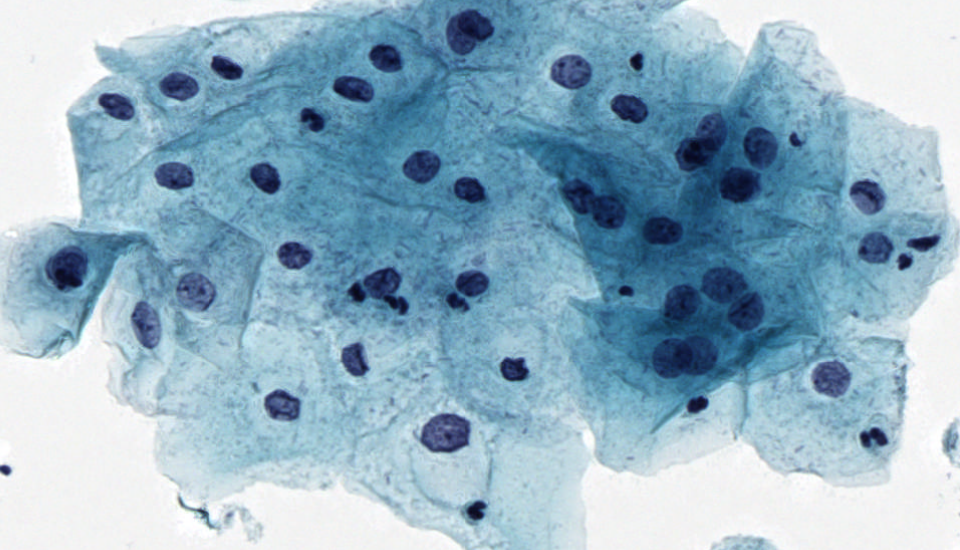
Papanicolaou-stained cervical cytology.
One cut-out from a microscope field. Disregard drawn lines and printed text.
Intermediate squamous cell(s).